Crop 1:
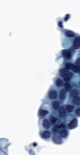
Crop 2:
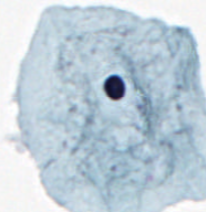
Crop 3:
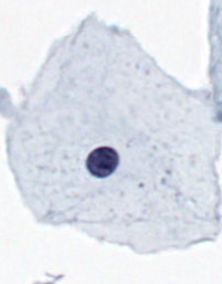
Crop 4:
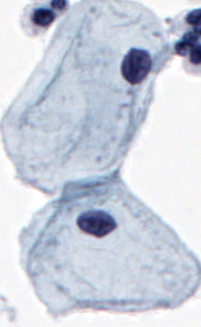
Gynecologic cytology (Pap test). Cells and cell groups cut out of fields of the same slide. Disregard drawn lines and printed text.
Crop 1: ASC-H
Crop 2: superficial squamous cell(s)
Crop 3: intermediate squamous cell(s)
Crop 4: intermediate squamous cell(s)